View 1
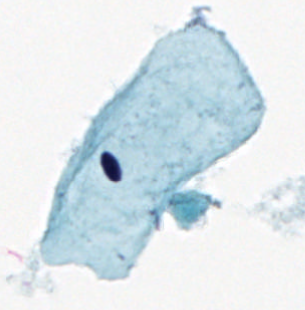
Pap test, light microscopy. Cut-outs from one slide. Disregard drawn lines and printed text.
Superficial squamous cell(s).
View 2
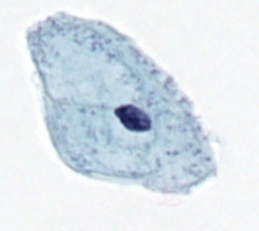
Intermediate squamous cell(s).
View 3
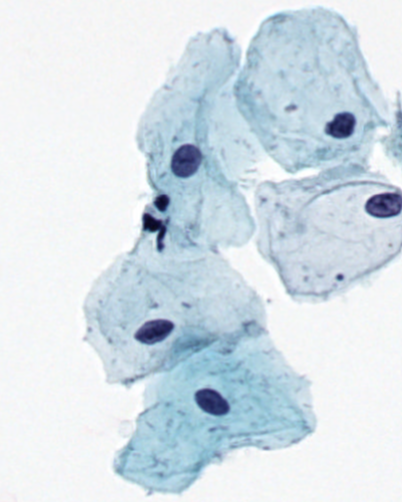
Interpretation: intermediate squamous cell(s).
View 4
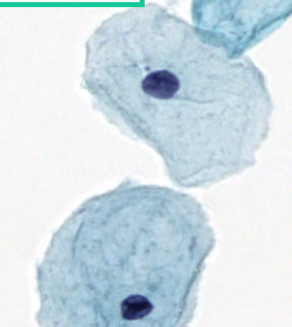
Read as intermediate squamous cell(s).